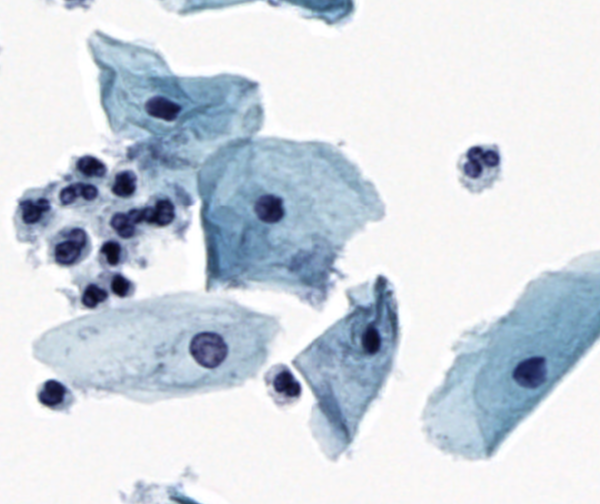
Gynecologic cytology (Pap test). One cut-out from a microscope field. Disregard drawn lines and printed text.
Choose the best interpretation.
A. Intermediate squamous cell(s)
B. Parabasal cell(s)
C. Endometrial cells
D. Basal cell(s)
A. Intermediate squamous cell(s)